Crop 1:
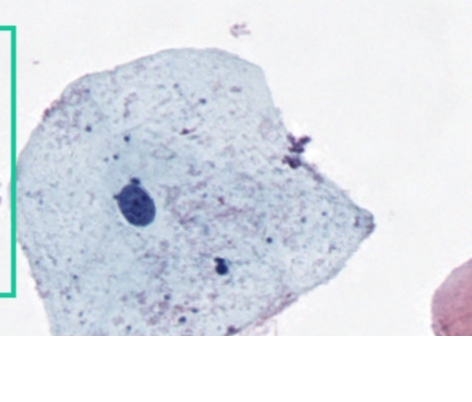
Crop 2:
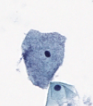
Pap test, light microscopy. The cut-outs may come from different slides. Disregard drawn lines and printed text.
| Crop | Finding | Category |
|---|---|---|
| 1 | intermediate squamous cell(s) | normal cellular component |
| 2 | Gardnerella vaginalis | organism |